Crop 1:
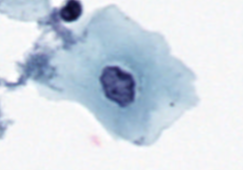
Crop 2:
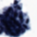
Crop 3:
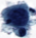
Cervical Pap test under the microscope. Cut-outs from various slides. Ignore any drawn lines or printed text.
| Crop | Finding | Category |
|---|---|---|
| 1 | intermediate squamous cell(s) | normal cellular component |
| 2 | polymorphonuclear neutrophil(s) | - |
| 3 | high-grade squamous intraepithelial lesion (HSIL) | epithelial cell abnormality, squamous |